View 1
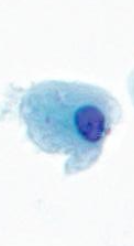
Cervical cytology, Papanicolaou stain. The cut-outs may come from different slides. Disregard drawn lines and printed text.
The finding here is squamous metaplasia.
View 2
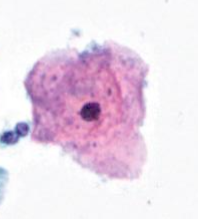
Interpretation: superficial squamous cell(s).
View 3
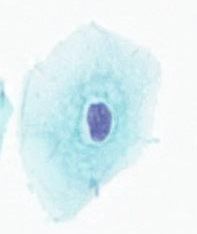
Seen here: intermediate squamous cell(s) (category: normal cellular component).
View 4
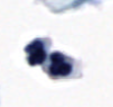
The finding here is polymorphonuclear neutrophil(s).
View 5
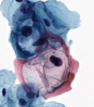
This shows LSIL.